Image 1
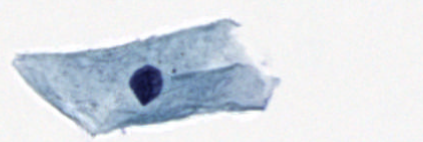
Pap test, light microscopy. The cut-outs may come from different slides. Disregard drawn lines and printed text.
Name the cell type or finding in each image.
Read as intermediate squamous cell(s).
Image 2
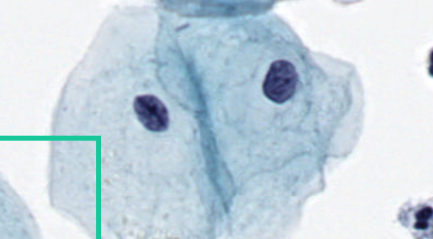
Interpretation: intermediate squamous cell(s).
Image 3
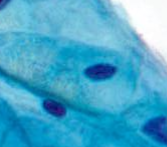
Superficial squamous cell(s). Category: normal cellular component.
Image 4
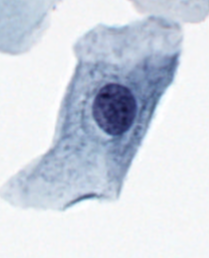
This shows intermediate squamous cell(s).
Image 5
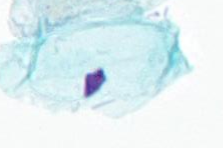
This shows superficial squamous cell(s).
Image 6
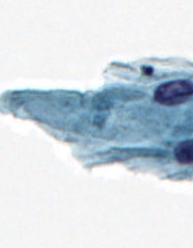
Intermediate squamous cell(s). Category: normal cellular component.